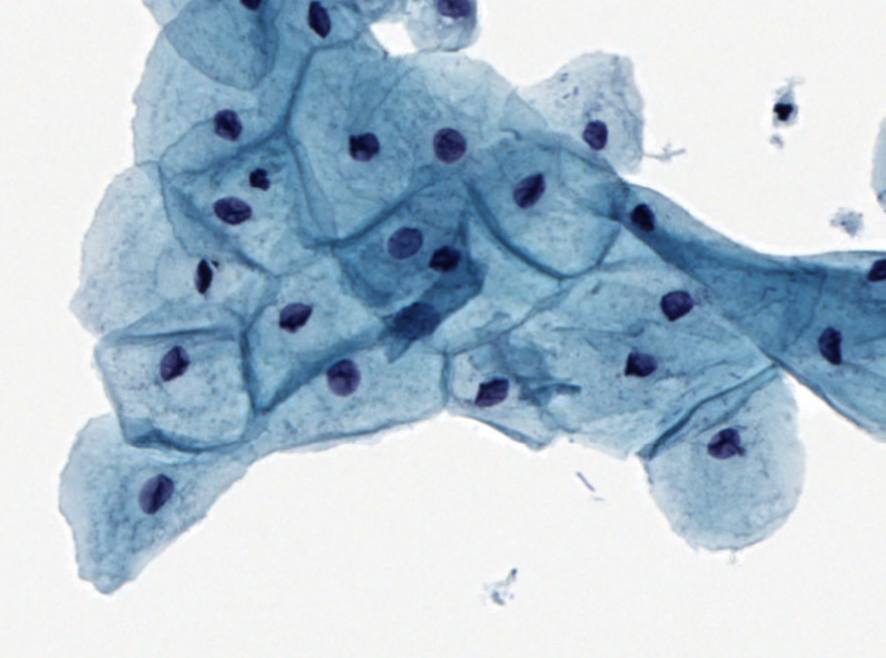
Papanicolaou-stained cervical cytology.
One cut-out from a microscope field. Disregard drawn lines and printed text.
Finding: intermediate squamous cell(s)
Category: normal cellular component